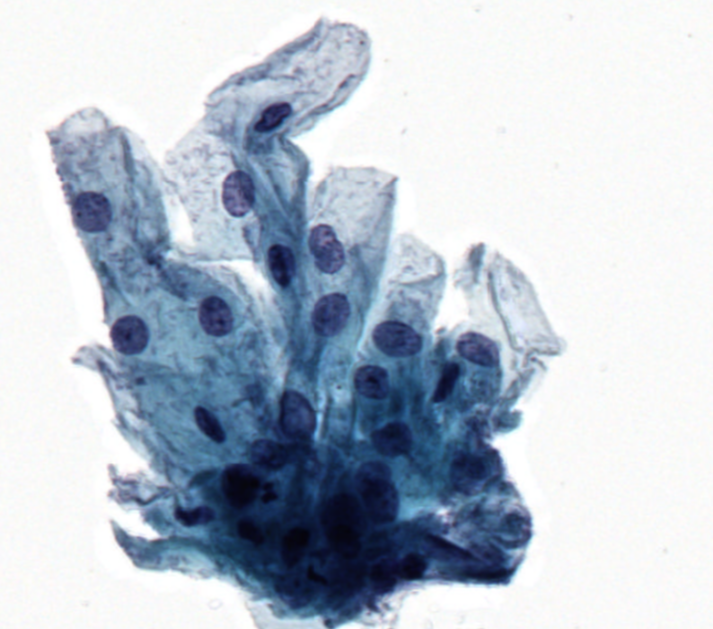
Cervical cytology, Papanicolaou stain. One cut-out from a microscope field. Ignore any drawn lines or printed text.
The finding here is intermediate squamous cell(s).